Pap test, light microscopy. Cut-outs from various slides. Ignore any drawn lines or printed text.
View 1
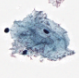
Finding: Gardnerella vaginalis (shift in flora suggestive of bacterial vaginosis)
Category: organism
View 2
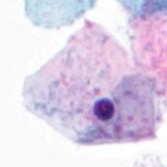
Finding: superficial squamous cell(s)
Category: normal cellular component
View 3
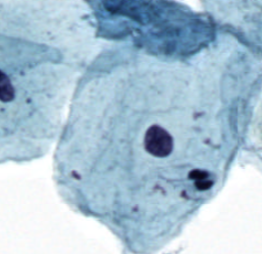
Finding: intermediate squamous cell(s)
Category: normal cellular component